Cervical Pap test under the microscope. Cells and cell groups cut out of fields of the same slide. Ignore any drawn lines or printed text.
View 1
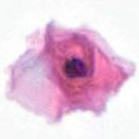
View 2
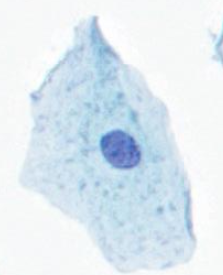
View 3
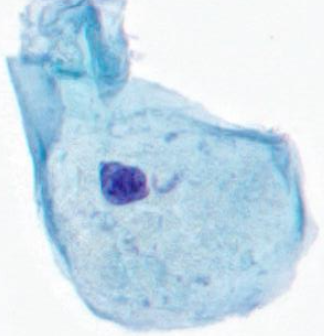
View 1: superficial squamous cell(s)
View 2: intermediate squamous cell(s)
View 3: intermediate squamous cell(s)